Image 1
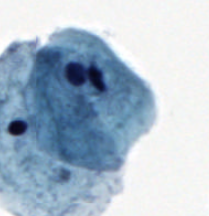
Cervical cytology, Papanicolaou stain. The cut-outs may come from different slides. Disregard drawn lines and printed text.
The finding here is intermediate squamous cell(s).
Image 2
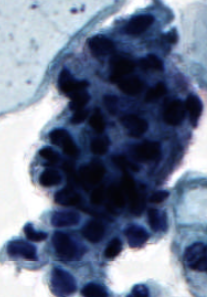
Endocervical glandular cell(s). Category: normal cellular component.
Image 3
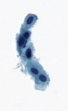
Seen here: parabasal cell(s) (category: normal cellular component).
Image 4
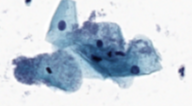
Interpretation: Gardnerella vaginalis (shift in flora suggestive of bacterial vaginosis).